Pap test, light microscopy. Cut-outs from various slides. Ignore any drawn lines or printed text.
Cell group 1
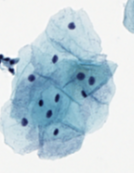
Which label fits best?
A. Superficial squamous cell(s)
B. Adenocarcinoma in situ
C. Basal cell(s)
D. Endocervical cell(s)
A. Superficial squamous cell(s)
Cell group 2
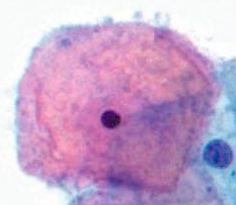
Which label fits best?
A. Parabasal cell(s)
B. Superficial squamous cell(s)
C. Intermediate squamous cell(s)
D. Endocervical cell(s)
B. Superficial squamous cell(s)
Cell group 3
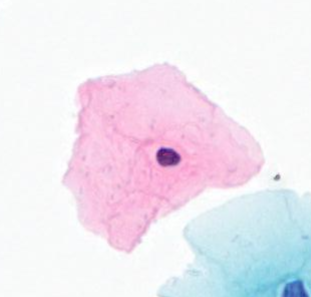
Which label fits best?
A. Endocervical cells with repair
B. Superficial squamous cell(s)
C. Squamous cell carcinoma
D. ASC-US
B. Superficial squamous cell(s)